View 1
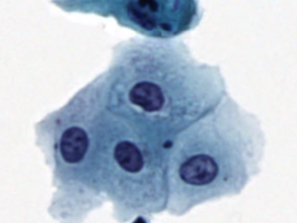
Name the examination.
Gynecologic cytology (Pap test).
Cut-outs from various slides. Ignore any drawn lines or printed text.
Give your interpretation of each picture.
This shows intermediate squamous cell(s).
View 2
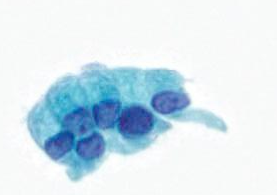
Read as endocervical cell(s).
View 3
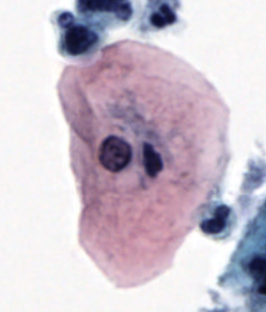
This shows superficial squamous cell(s).
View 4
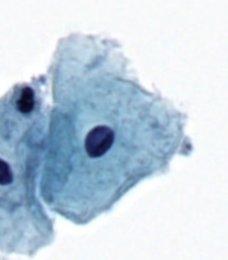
Intermediate squamous cell(s). Category: normal cellular component.
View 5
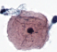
The finding here is superficial squamous cell(s).
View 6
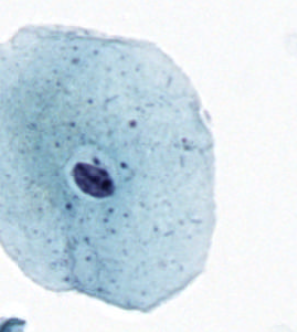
This shows intermediate squamous cell(s).